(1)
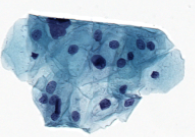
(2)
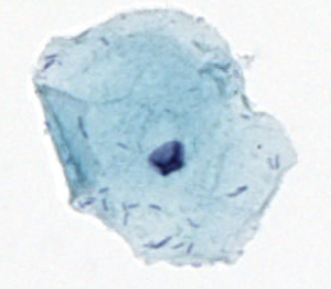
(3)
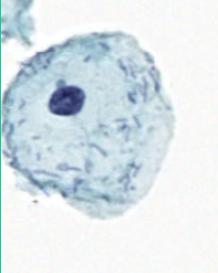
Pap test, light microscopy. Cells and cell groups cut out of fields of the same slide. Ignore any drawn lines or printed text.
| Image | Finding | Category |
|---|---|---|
| 1 | LSIL | epithelial cell abnormality, squamous |
| 2 | superficial squamous cell(s) | normal cellular component |
| 3 | intermediate squamous cell(s) | normal cellular component |